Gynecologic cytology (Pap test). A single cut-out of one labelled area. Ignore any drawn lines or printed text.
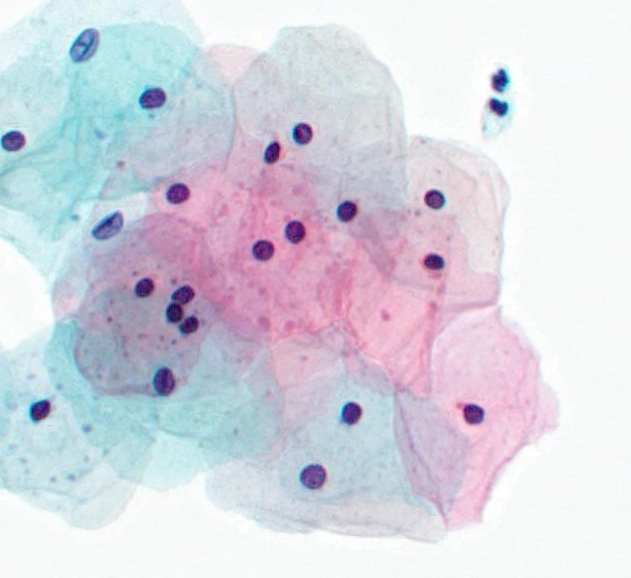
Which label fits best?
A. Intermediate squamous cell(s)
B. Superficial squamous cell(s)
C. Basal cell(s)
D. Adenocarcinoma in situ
B. Superficial squamous cell(s)